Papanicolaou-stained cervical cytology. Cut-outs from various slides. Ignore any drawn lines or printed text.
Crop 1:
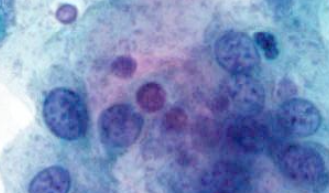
Finding: high-grade squamous intraepithelial lesion (HSIL)
Category: epithelial cell abnormality, squamous
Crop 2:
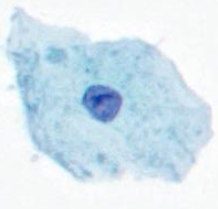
Finding: intermediate squamous cell(s)
Category: normal cellular component
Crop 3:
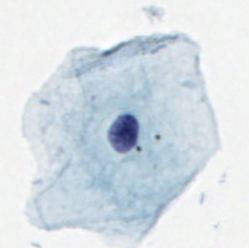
Finding: intermediate squamous cell(s)
Category: normal cellular component
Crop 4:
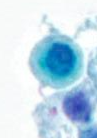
Finding: parabasal cell(s)
Category: normal cellular component
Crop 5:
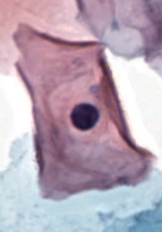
Finding: superficial squamous cell(s)
Category: normal cellular component